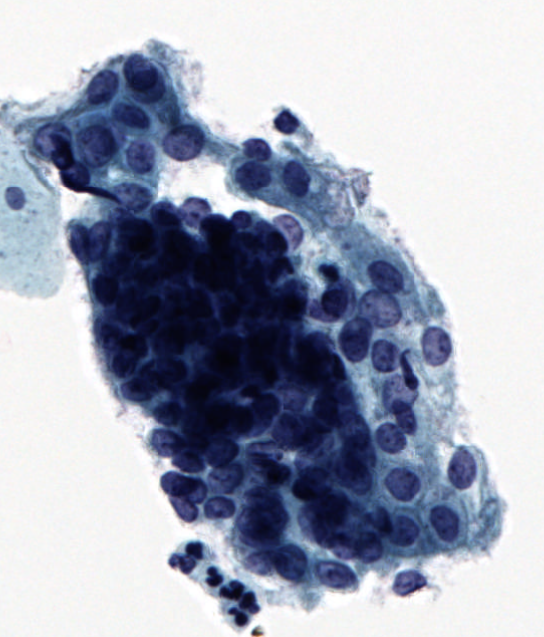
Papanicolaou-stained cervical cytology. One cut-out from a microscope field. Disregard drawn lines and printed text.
{"finding": "HSIL", "category": "epithelial cell abnormality, squamous"}